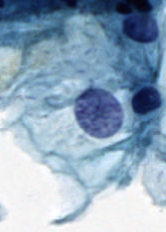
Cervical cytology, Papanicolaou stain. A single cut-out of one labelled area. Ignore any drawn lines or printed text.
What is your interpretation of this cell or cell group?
Atypical squamous cells of undetermined significance (ASC-US).